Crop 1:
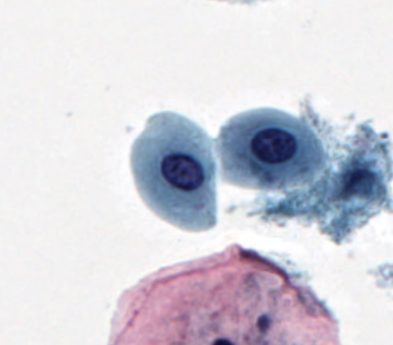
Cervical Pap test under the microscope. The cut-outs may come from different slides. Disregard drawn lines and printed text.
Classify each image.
This shows parabasal cell(s).
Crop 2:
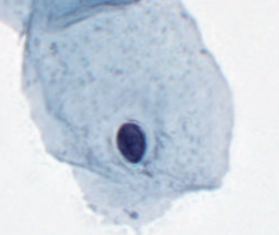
Interpretation: intermediate squamous cell(s).
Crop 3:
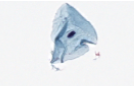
Intermediate squamous cell(s). Category: normal cellular component.
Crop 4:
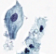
Interpretation: squamous metaplasia.
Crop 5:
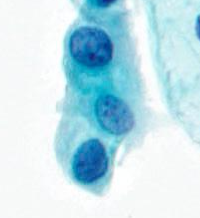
Seen here: LSIL (category: epithelial cell abnormality, squamous).